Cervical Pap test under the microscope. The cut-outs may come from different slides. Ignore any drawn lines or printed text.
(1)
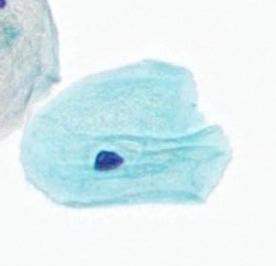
Finding: intermediate squamous cell(s)
Category: normal cellular component
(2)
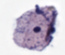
Finding: superficial squamous cell(s)
Category: normal cellular component
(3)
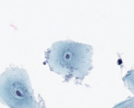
Finding: squamous cell(s) with a perinuclear halo
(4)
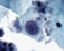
Finding: atypical squamous cells of undetermined significance (ASC-US)
Category: epithelial cell abnormality, squamous
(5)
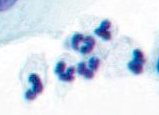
Finding: neutrophil(s)